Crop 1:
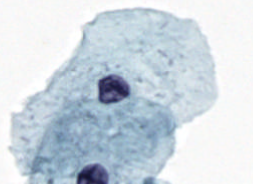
Gynecologic cytology (Pap test).
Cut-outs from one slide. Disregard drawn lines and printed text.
Read as intermediate squamous cell(s).
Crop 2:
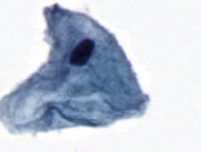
Seen here: superficial squamous cell(s) (category: normal cellular component).
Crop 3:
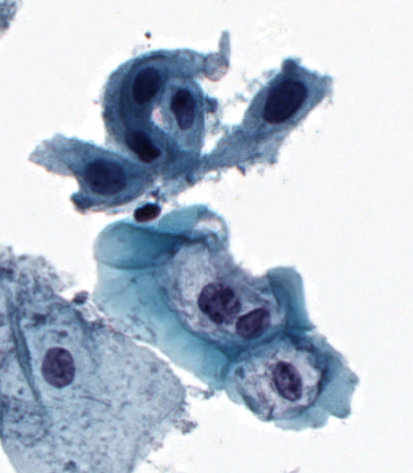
Low-grade squamous intraepithelial lesion (LSIL).
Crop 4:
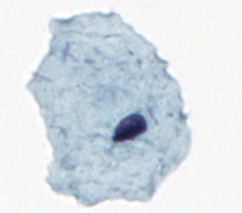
The finding here is intermediate squamous cell(s).